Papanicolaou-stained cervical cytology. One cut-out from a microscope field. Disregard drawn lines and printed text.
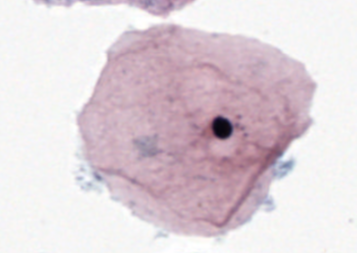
This shows superficial squamous cell(s).